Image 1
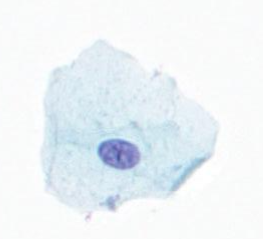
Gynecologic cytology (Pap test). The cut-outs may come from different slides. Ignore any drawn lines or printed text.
{"finding": "intermediate squamous cell(s)", "category": "normal cellular component"}
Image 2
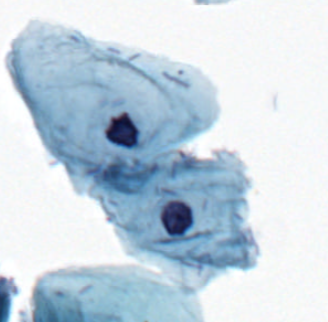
{"finding": "intermediate squamous cell(s)", "category": "normal cellular component"}
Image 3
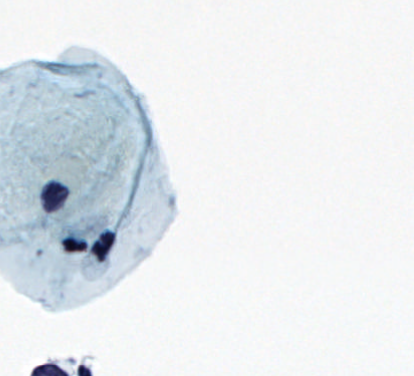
{"finding": "intermediate squamous cell(s)", "category": "normal cellular component"}
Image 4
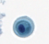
{"finding": "parabasal cell(s)", "category": "normal cellular component"}
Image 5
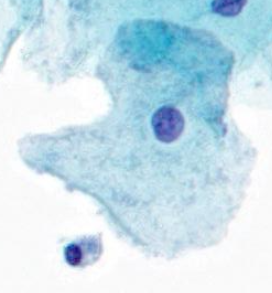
{"finding": "ASC-US", "category": "epithelial cell abnormality, squamous"}